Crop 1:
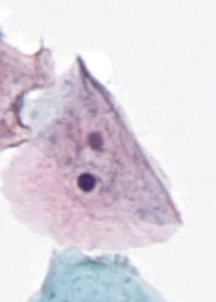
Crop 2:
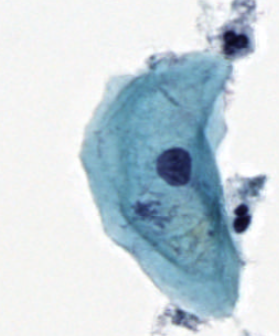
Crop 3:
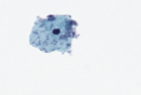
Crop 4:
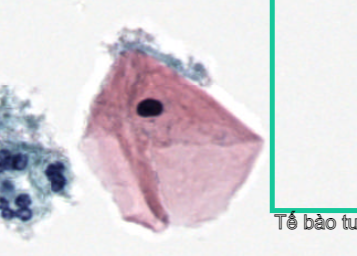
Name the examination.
Cervical Pap test under the microscope.
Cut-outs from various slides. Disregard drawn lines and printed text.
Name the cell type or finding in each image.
Crop 1: superficial squamous cell(s)
Crop 2: intermediate squamous cell(s)
Crop 3: Gardnerella vaginalis
Crop 4: superficial squamous cell(s)